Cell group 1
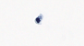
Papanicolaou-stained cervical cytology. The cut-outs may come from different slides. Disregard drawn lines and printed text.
Interpretation: polymorphonuclear neutrophil(s).
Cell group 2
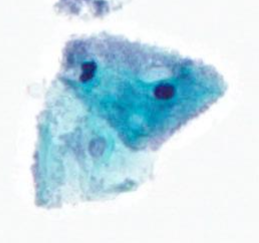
The finding here is Gardnerella vaginalis (shift in flora suggestive of bacterial vaginosis).
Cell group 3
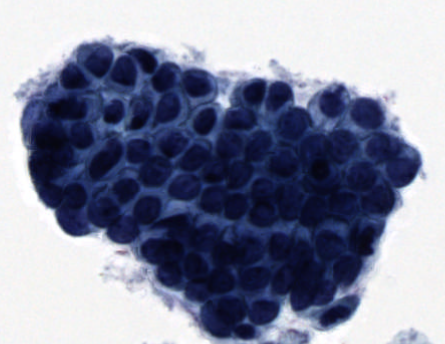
This shows endocervical cell(s).
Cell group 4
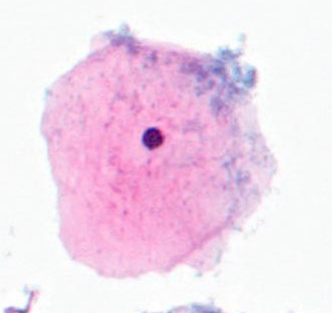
This shows superficial squamous cell(s).
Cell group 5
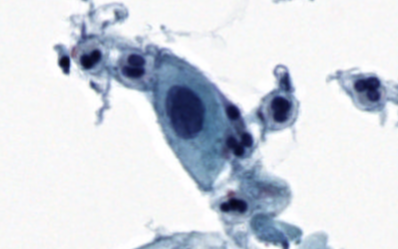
Squamous metaplasia. Category: non-neoplastic finding.